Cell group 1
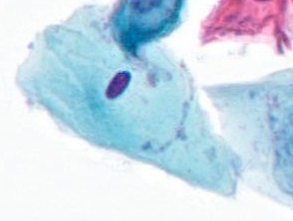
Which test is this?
Cervical cytology, Papanicolaou stain.
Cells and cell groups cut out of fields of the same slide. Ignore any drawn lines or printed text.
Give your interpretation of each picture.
Read as superficial squamous cell(s).
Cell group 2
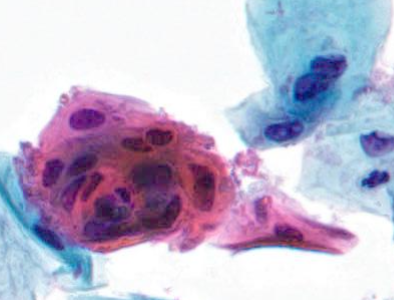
The finding here is ASC-US.
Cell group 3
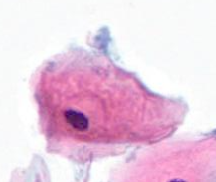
The finding here is superficial squamous cell(s).
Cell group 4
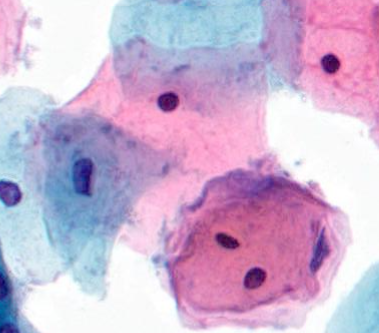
This shows superficial squamous cell(s).
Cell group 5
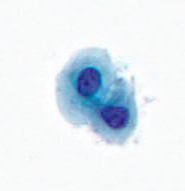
Seen here: squamous metaplasia (category: non-neoplastic finding).